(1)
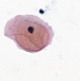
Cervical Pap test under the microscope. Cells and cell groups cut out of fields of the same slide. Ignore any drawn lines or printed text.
The finding here is superficial squamous cell(s).
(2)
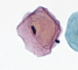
The finding here is superficial squamous cell(s).